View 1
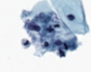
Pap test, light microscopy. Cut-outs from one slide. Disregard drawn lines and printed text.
Finding: neutrophil(s)
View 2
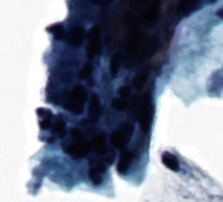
Finding: neutrophil(s)